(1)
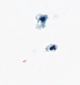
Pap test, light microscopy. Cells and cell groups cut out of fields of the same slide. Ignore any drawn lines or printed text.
{"finding": "neutrophil(s)"}
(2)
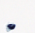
{"finding": "neutrophil(s)"}
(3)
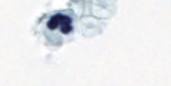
{"finding": "neutrophil(s)"}
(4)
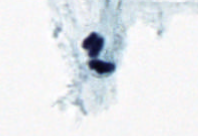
{"finding": "neutrophil(s)"}
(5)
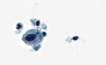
{"finding": "parabasal cell(s)", "category": "normal cellular component"}